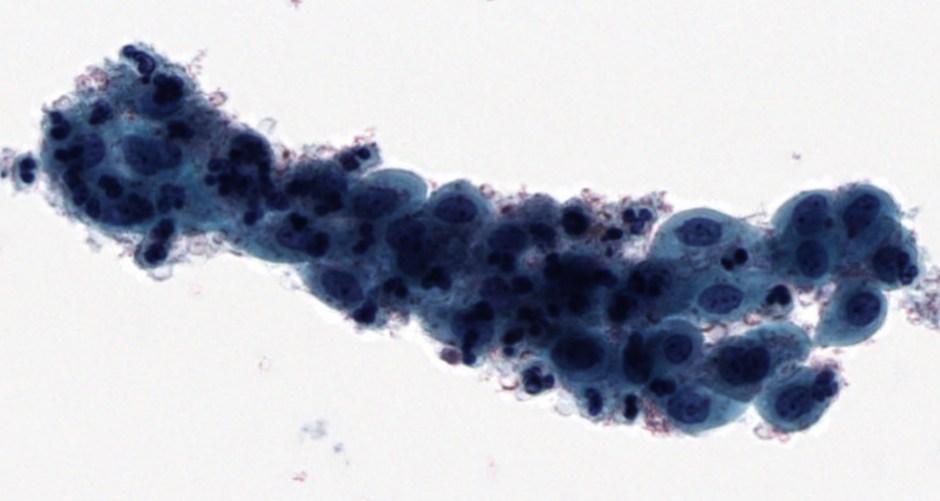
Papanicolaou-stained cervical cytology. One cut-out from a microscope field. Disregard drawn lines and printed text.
Read as parabasal cell(s).